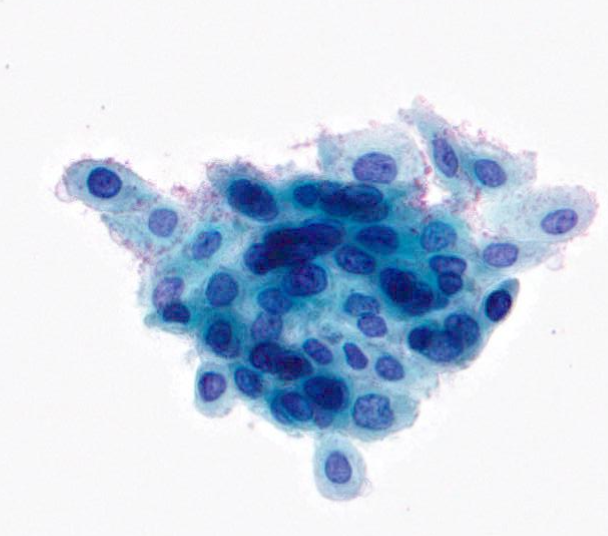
Cervical cytology, Papanicolaou stain.
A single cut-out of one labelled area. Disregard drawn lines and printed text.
This shows HSIL.